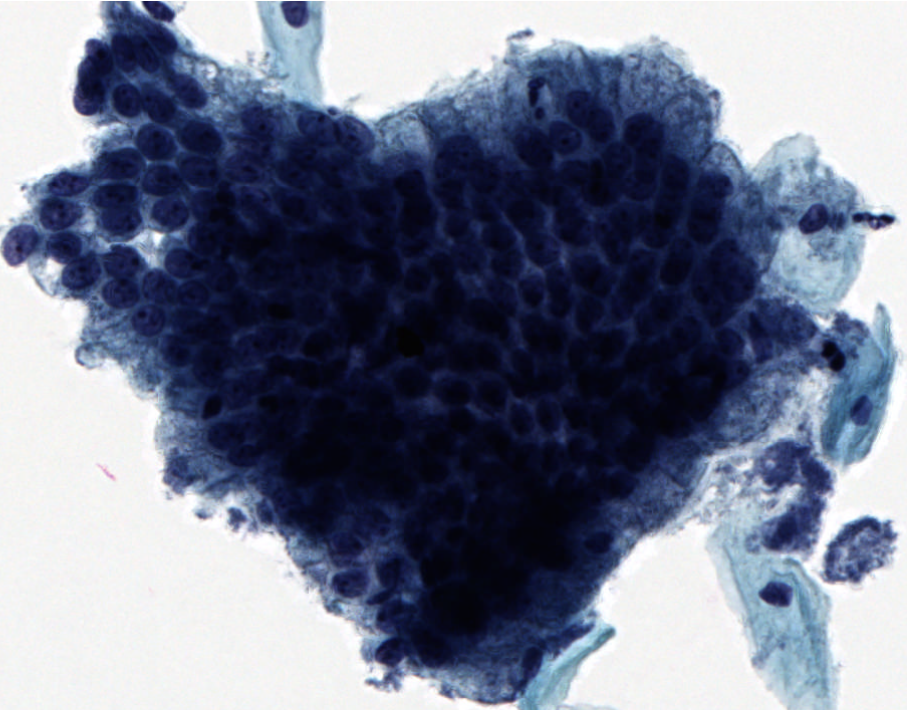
Pap test, light microscopy.
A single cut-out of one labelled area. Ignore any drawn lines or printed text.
The finding here is endocervical glandular cell(s).